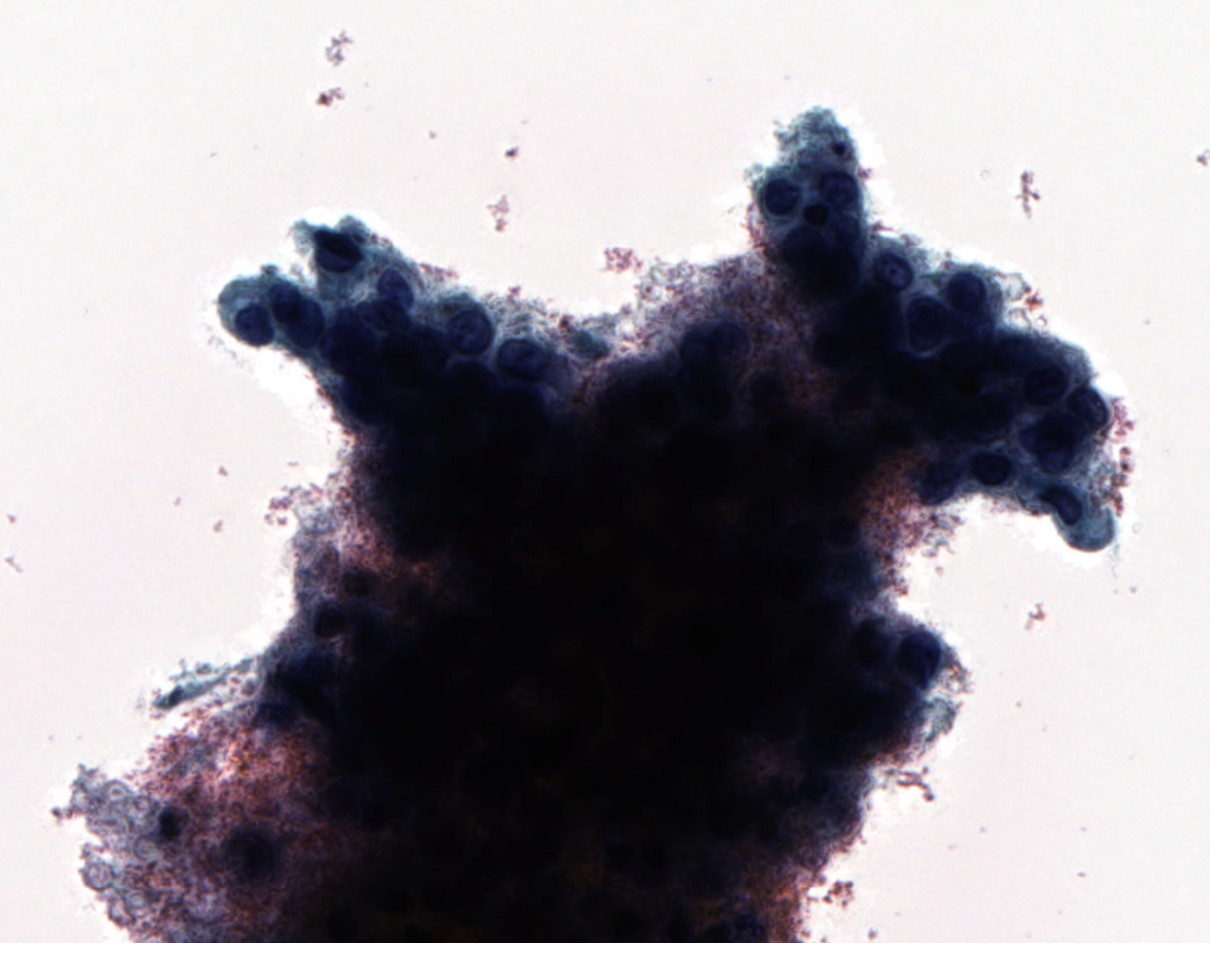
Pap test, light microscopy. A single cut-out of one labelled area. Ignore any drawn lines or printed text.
Finding: squamous cell carcinoma
Category: epithelial cell abnormality, squamous